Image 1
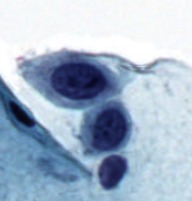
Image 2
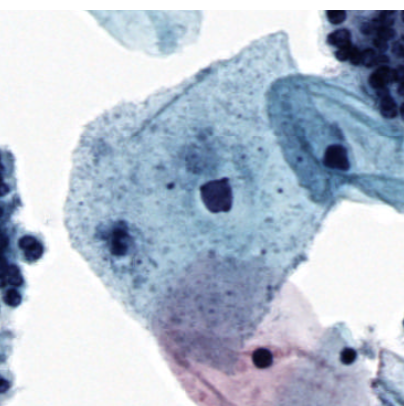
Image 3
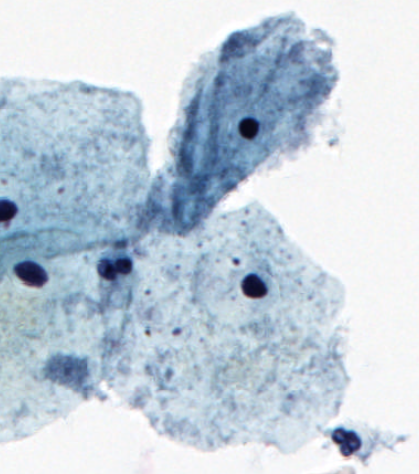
Papanicolaou-stained cervical cytology.
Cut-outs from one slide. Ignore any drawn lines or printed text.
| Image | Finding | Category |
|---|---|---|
| 1 | squamous metaplasia | non-neoplastic finding |
| 2 | Gardnerella vaginalis | organism |
| 3 | Gardnerella vaginalis | organism |